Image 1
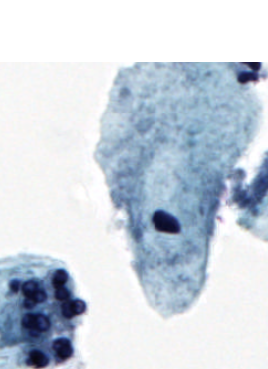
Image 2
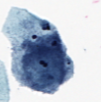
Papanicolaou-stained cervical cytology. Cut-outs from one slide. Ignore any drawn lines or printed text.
{"image_1": "Gardnerella vaginalis", "image_2": "Gardnerella vaginalis"}